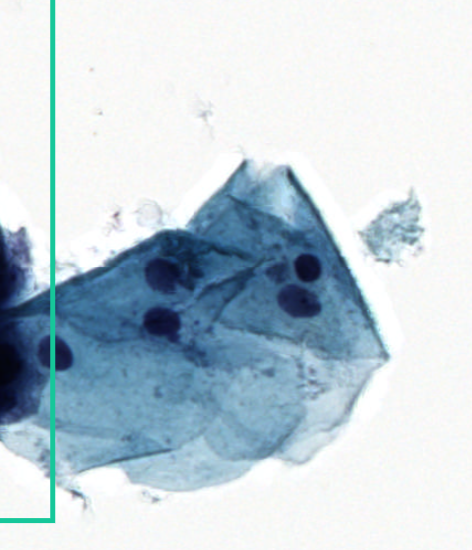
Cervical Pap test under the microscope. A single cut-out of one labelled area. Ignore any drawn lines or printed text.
Finding: intermediate squamous cell(s)
Category: normal cellular component